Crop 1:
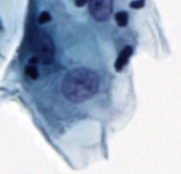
Pap test, light microscopy.
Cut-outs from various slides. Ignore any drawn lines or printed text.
Finding: intermediate squamous cell(s)
Category: normal cellular component
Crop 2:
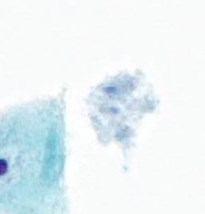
Finding: Trichomonas vaginalis
Category: organism
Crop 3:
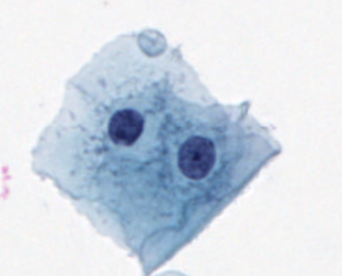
Finding: intermediate squamous cell(s)
Category: normal cellular component
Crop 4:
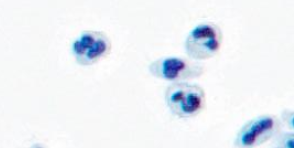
Finding: polymorphonuclear neutrophil(s)
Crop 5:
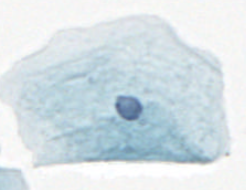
Finding: intermediate squamous cell(s)
Category: normal cellular component
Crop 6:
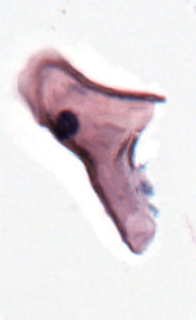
Finding: superficial squamous cell(s)
Category: normal cellular component
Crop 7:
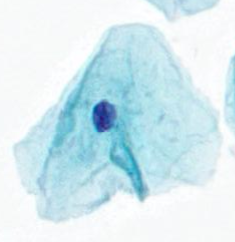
Finding: intermediate squamous cell(s)
Category: normal cellular component
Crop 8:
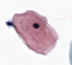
Finding: superficial squamous cell(s)
Category: normal cellular component